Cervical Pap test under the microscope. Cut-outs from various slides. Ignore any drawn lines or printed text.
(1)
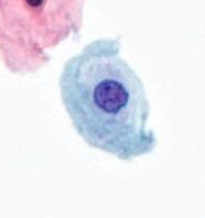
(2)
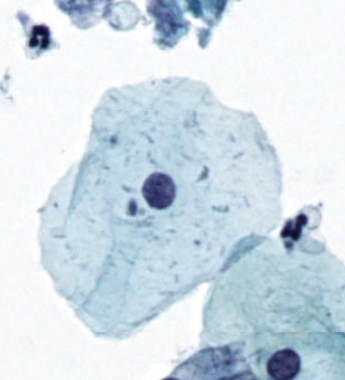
{"image_1": "squamous metaplasia", "image_2": "intermediate squamous cell(s)"}